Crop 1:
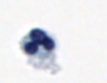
Pap test, light microscopy.
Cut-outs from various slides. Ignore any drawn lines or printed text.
The finding here is neutrophil(s).
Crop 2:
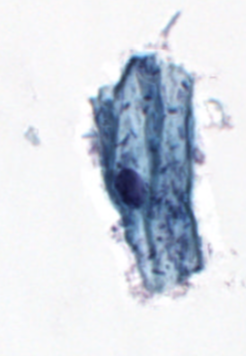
Interpretation: intermediate squamous cell(s).
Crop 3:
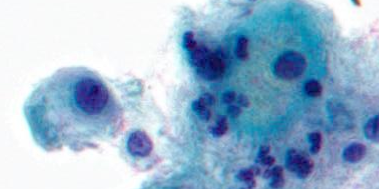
The finding here is LSIL.